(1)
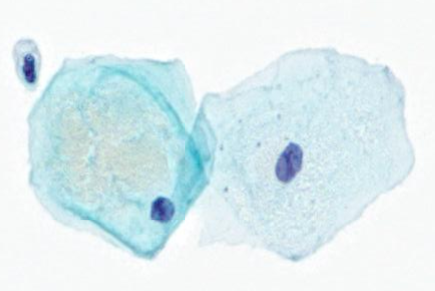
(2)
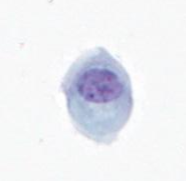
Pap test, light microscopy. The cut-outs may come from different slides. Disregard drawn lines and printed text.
Image 1: intermediate squamous cell(s)
Image 2: squamous metaplasia